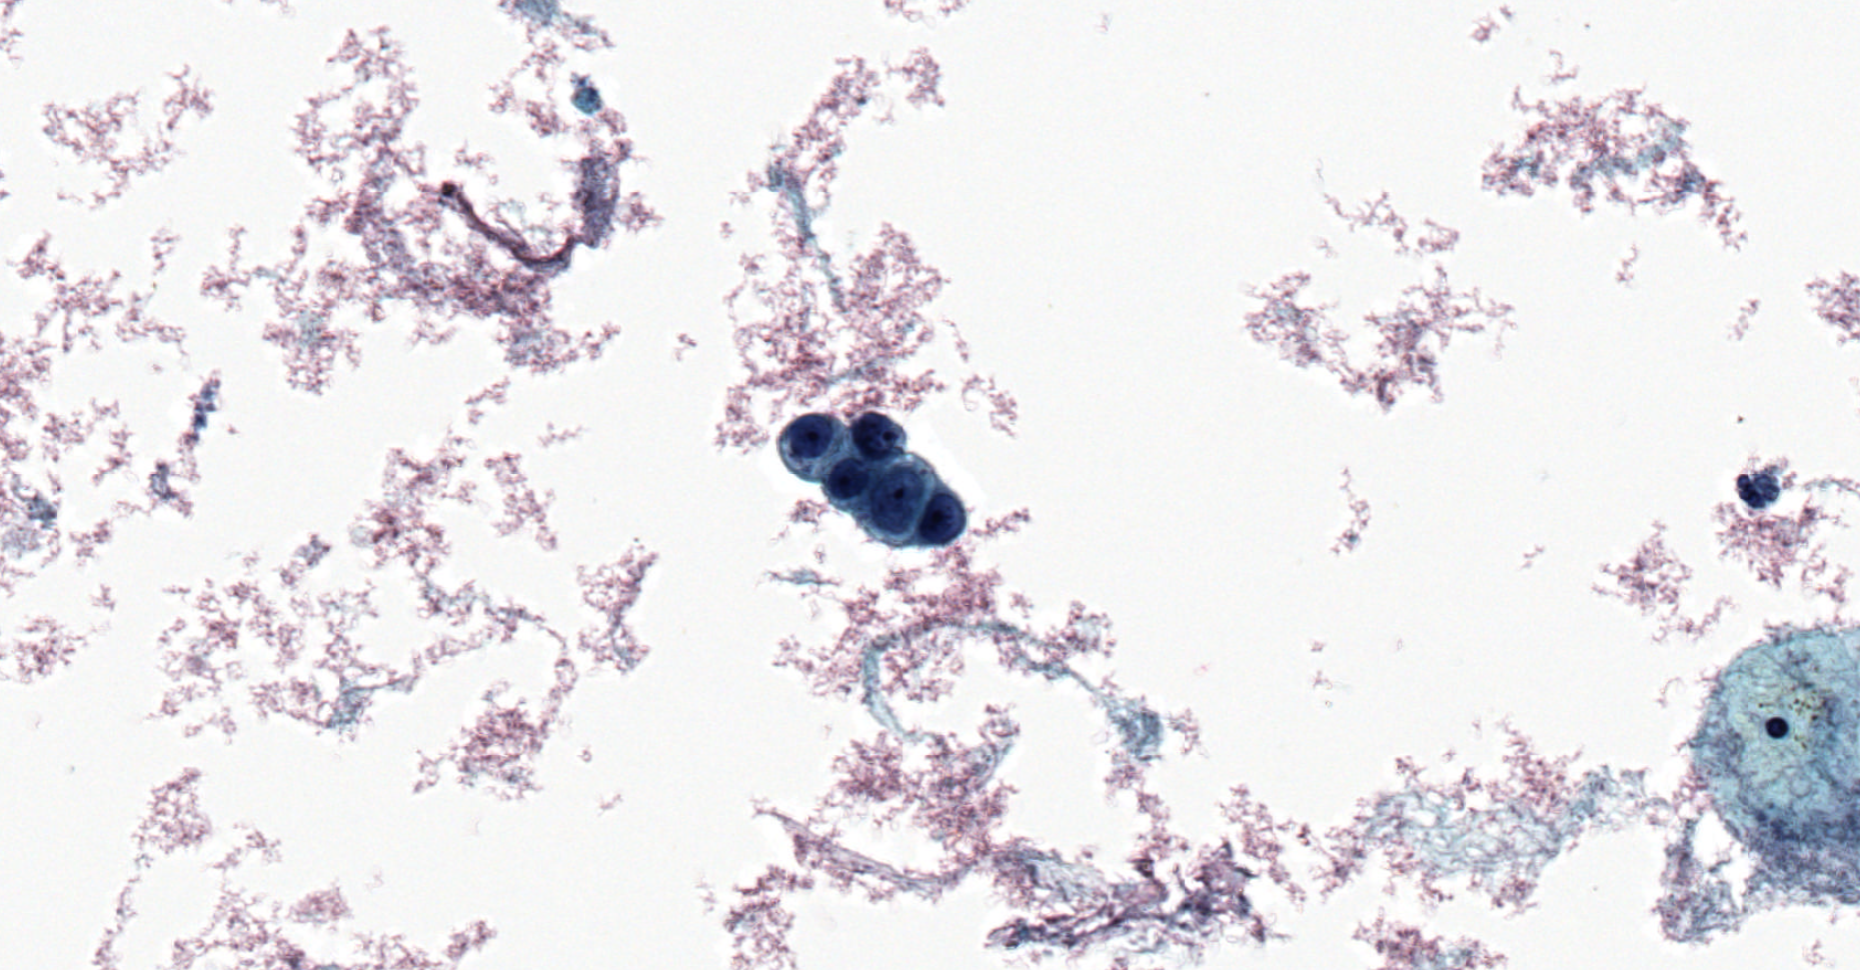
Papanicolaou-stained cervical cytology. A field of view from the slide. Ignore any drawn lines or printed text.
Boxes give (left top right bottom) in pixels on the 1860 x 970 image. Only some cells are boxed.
Endocervical adenocarcinoma at (756 335 1071 617)
Superficial squamous cell(s) at (1667 578 1860 934)